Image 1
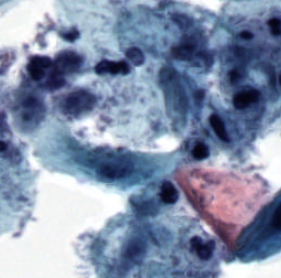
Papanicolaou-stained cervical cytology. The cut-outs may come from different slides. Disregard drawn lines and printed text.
Interpretation: Gardnerella vaginalis.
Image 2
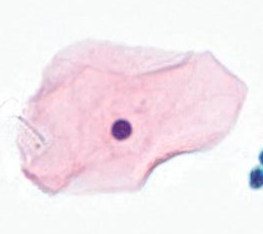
Read as superficial squamous cell(s).
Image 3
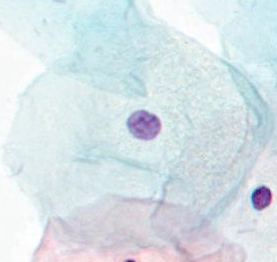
Read as intermediate squamous cell(s).